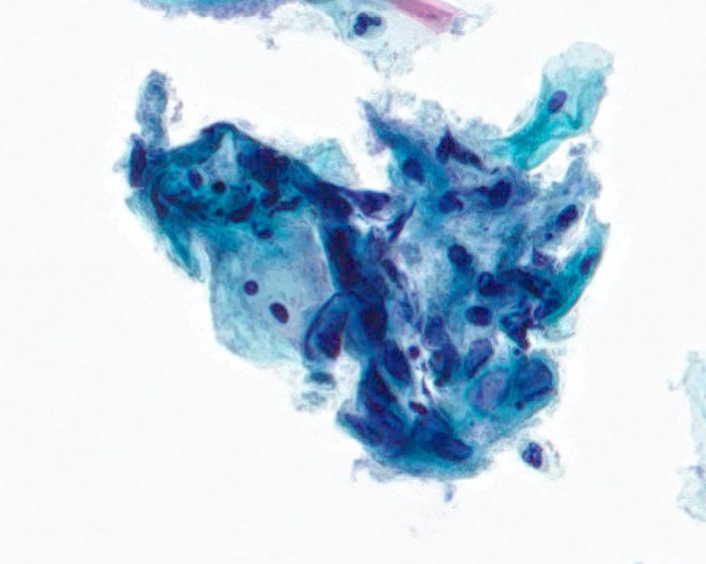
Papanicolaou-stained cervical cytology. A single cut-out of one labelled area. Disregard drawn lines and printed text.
HSV-infected cell(s). Category: organism.